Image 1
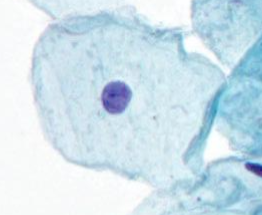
Cervical Pap test under the microscope.
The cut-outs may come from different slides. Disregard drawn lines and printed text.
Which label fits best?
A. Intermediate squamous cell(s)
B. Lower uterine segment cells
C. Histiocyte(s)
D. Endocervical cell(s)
A. Intermediate squamous cell(s)
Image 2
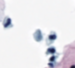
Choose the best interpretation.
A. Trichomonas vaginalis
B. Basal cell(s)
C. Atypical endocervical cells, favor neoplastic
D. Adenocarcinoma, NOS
A. Trichomonas vaginalis
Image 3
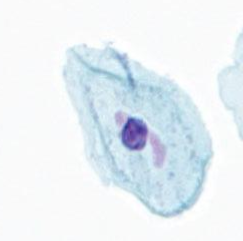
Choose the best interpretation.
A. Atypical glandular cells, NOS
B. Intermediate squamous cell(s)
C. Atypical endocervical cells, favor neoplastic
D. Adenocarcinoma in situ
B. Intermediate squamous cell(s)